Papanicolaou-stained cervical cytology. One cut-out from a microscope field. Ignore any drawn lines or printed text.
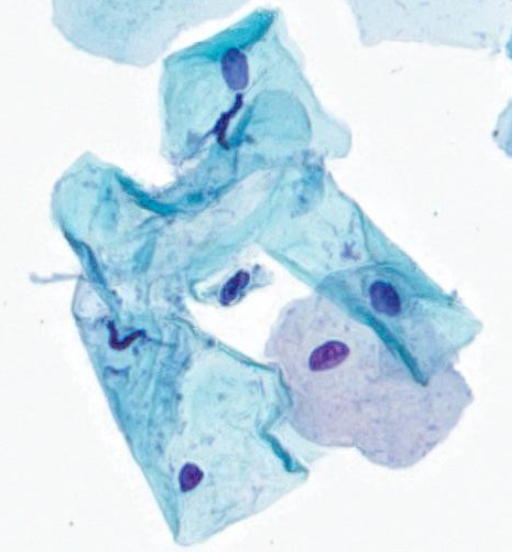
Finding: superficial squamous cell(s)
Category: normal cellular component